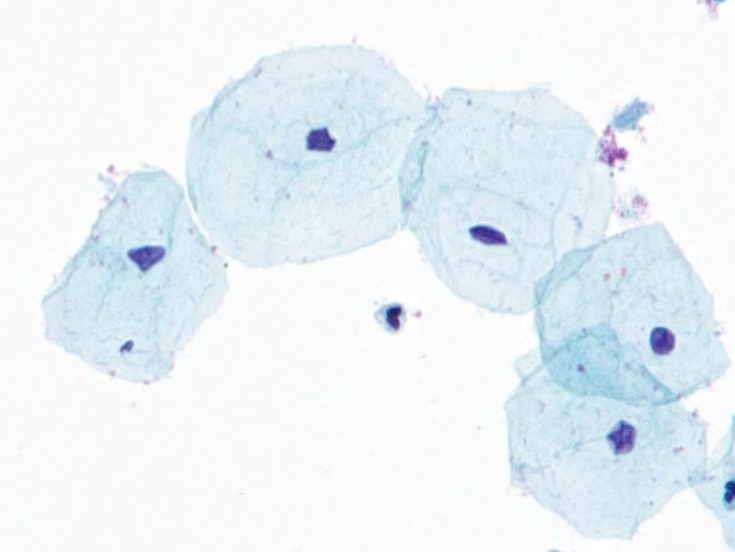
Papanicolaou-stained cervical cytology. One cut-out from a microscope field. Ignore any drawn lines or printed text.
Read as intermediate squamous cell(s).